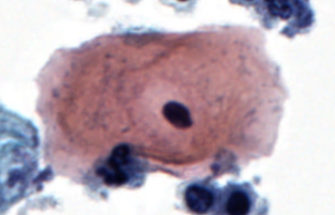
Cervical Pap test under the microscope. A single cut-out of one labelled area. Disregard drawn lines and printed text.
This shows superficial squamous cell(s).